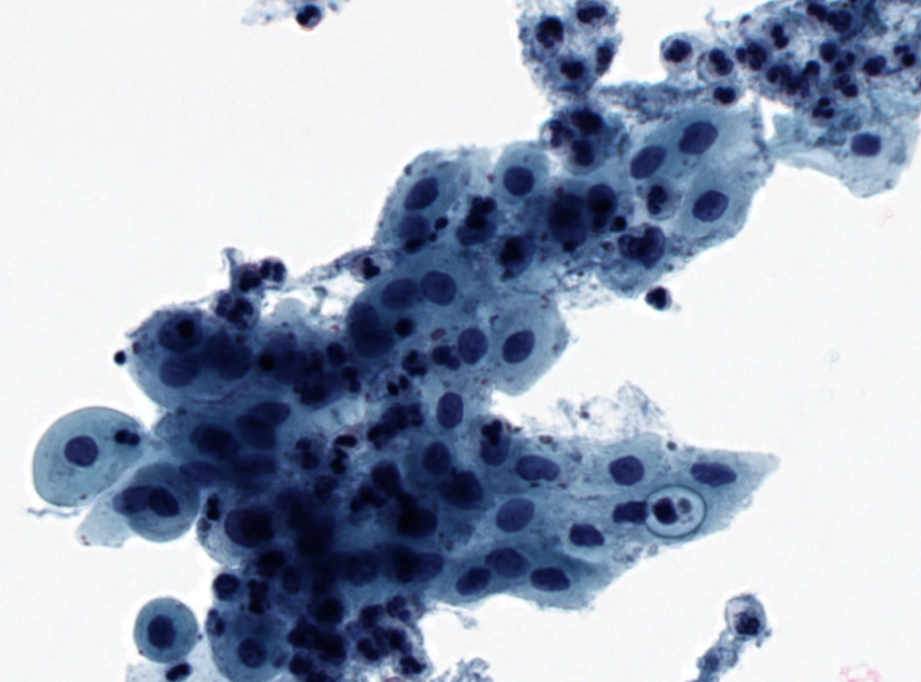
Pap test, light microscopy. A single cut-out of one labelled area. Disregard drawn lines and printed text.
Seen here: squamous metaplasia (category: non-neoplastic finding).